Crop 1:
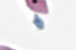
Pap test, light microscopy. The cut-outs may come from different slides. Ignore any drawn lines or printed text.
Trichomonas vaginalis.
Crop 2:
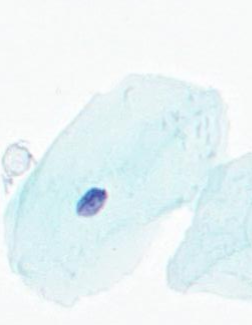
Intermediate squamous cell(s).
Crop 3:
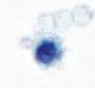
The finding here is polymorphonuclear neutrophil(s).
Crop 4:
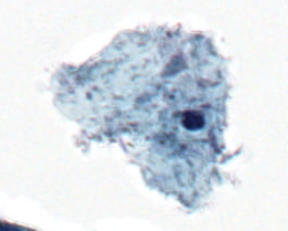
Seen here: Gardnerella vaginalis (category: organism).
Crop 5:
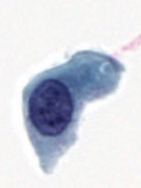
Seen here: atypical squamous cells, cannot exclude HSIL (ASC-H) (category: epithelial cell abnormality, squamous).
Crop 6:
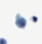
Interpretation: Trichomonas vaginalis.
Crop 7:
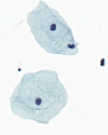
Intermediate squamous cell(s).
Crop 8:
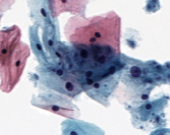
Gardnerella vaginalis.